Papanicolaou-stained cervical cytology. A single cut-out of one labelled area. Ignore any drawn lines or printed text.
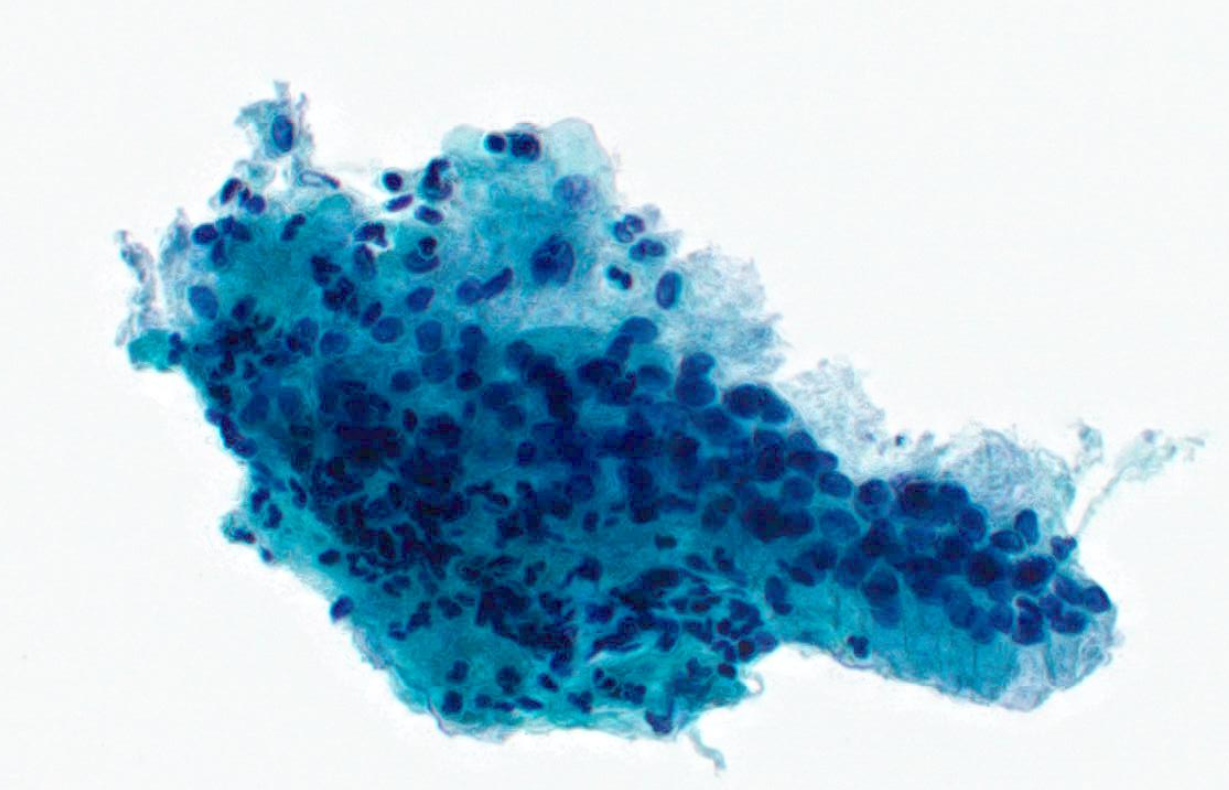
The finding here is endocervical glandular cell(s).